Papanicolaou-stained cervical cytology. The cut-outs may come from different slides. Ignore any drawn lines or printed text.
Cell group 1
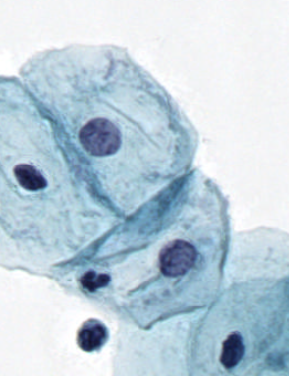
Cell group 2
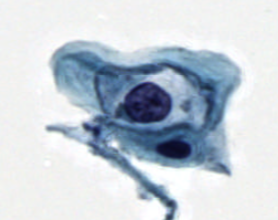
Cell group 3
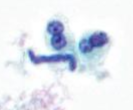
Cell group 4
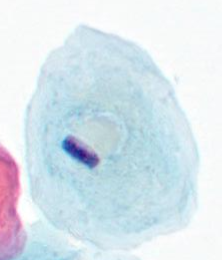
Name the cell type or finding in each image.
Cell group 1: intermediate squamous cell(s)
Cell group 2: LSIL
Cell group 3: neutrophil(s)
Cell group 4: superficial squamous cell(s)